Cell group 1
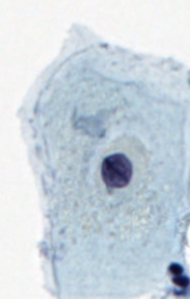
Papanicolaou-stained cervical cytology.
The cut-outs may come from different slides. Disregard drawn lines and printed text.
The finding here is intermediate squamous cell(s).
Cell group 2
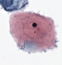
Interpretation: superficial squamous cell(s).
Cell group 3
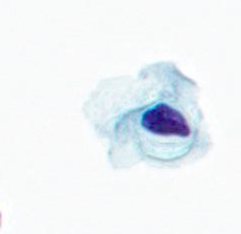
Low-grade squamous intraepithelial lesion (LSIL).
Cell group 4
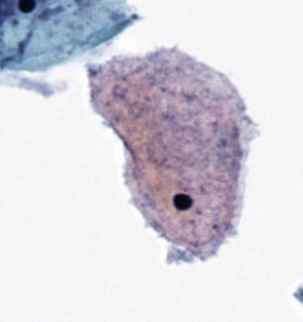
Interpretation: superficial squamous cell(s).
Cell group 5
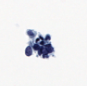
Read as neutrophil(s).
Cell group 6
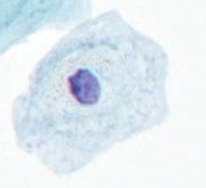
Read as intermediate squamous cell(s).